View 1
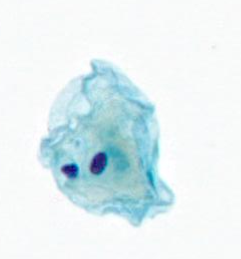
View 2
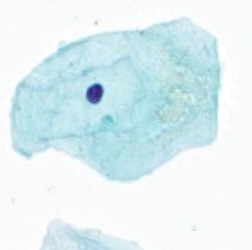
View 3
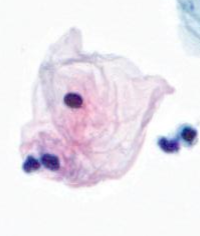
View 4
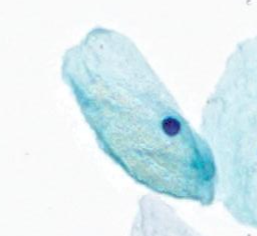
Cervical Pap test under the microscope.
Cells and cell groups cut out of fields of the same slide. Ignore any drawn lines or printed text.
{"view_1": "superficial squamous cell(s)", "view_2": "superficial squamous cell(s)", "view_3": "superficial squamous cell(s)", "view_4": "superficial squamous cell(s)"}